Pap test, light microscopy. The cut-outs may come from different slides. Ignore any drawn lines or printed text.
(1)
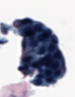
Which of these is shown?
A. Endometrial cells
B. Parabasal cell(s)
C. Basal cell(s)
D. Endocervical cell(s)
D. Endocervical cell(s)
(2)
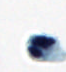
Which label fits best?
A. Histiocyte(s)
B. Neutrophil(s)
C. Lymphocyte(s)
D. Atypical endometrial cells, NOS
B. Neutrophil(s)
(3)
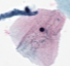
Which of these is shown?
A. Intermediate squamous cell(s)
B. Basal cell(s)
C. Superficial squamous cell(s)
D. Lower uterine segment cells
C. Superficial squamous cell(s)